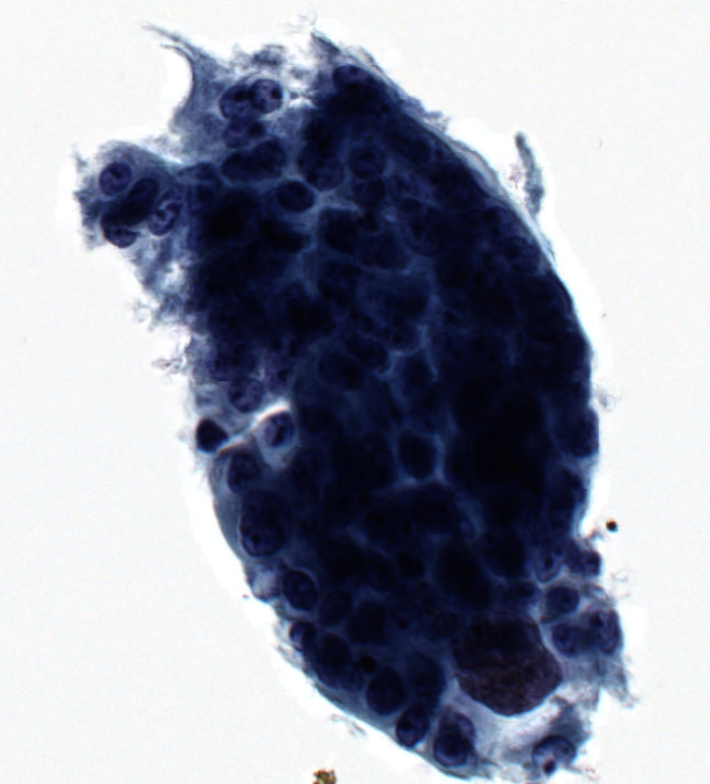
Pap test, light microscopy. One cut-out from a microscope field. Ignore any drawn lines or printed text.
Read as atypical glandular cells, favor neoplastic (AGC-FN).